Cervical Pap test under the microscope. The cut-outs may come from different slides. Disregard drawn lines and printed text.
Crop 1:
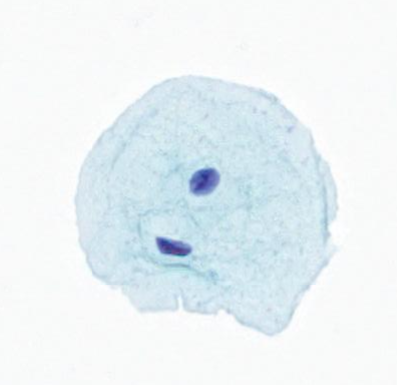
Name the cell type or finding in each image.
The finding here is intermediate squamous cell(s).
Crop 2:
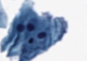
Gardnerella vaginalis (shift in flora suggestive of bacterial vaginosis).